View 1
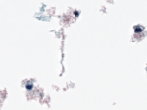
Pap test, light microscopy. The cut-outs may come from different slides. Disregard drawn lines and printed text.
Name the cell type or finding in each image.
Read as Candida spp.
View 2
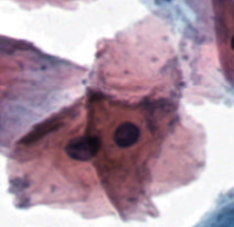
Interpretation: superficial squamous cell(s).
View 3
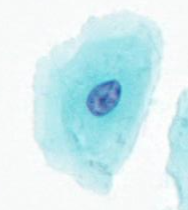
Intermediate squamous cell(s).
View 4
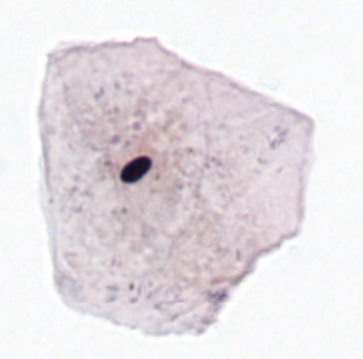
Superficial squamous cell(s). Category: normal cellular component.
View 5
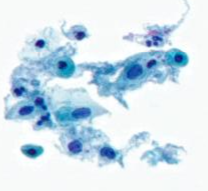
Seen here: squamous metaplasia (category: non-neoplastic finding).